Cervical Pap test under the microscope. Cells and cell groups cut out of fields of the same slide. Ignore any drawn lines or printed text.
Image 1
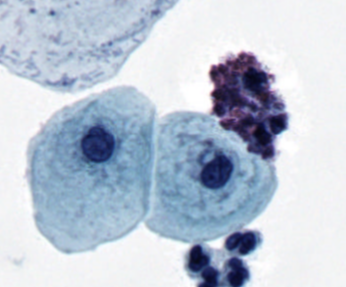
Finding: squamous metaplasia
Category: non-neoplastic finding
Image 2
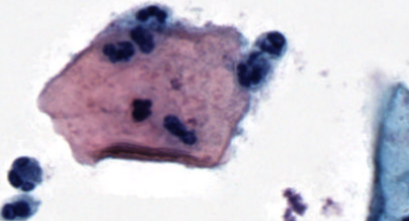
Finding: superficial squamous cell(s)
Category: normal cellular component
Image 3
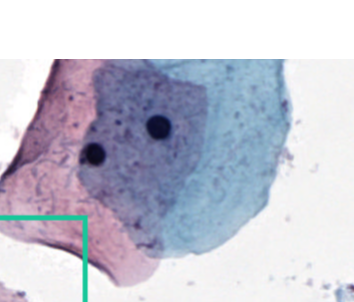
Finding: superficial squamous cell(s)
Category: normal cellular component
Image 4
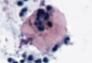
Finding: Gardnerella vaginalis
Category: organism
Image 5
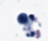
Finding: ASC-H
Category: epithelial cell abnormality, squamous